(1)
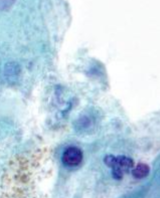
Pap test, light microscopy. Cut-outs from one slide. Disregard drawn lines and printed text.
{"finding": "Trichomonas vaginalis", "category": "organism"}
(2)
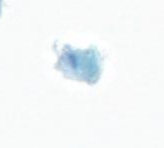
{"finding": "Trichomonas vaginalis", "category": "organism"}